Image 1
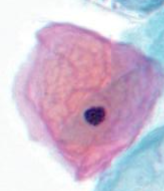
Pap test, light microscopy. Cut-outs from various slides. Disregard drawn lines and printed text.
Superficial squamous cell(s). Category: normal cellular component.
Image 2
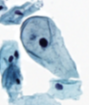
Interpretation: intermediate squamous cell(s).
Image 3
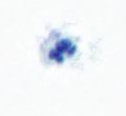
Read as neutrophil(s).
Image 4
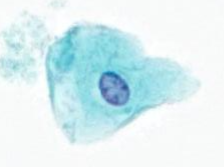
Intermediate squamous cell(s).
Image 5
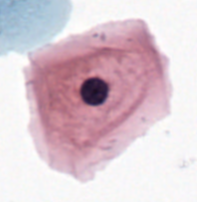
The finding here is superficial squamous cell(s).